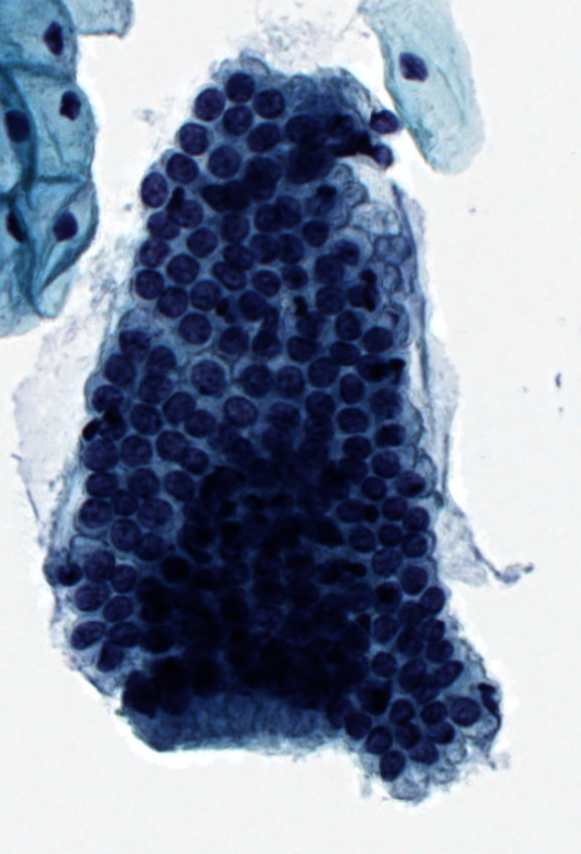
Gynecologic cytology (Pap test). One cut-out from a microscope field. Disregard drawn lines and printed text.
This shows endocervical cell(s).